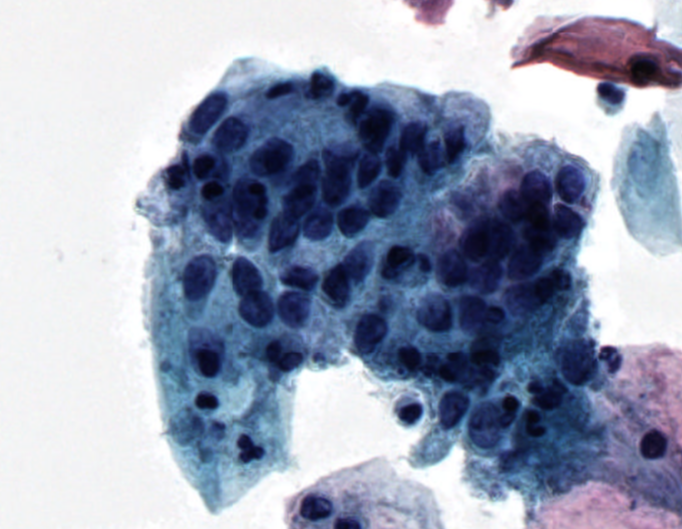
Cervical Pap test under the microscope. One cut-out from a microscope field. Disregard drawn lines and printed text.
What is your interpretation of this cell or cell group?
Endocervical glandular cell(s).